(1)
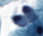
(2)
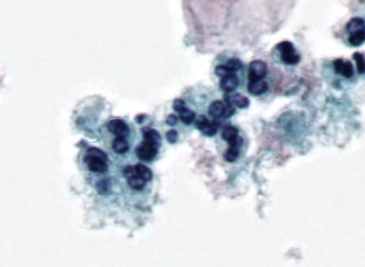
Papanicolaou-stained cervical cytology.
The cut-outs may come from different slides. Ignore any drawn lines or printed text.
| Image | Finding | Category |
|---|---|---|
| 1 | endocervical glandular cell(s) | normal cellular component |
| 2 | neutrophil(s) | - |